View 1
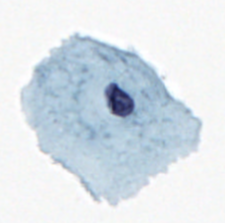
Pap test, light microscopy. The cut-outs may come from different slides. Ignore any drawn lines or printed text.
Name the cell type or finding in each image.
This shows intermediate squamous cell(s).
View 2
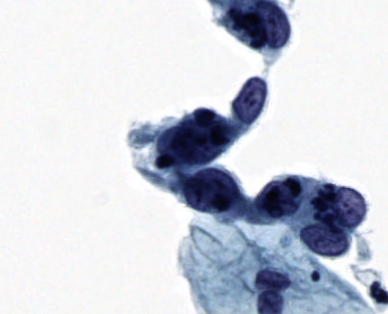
HSIL. Category: epithelial cell abnormality, squamous.
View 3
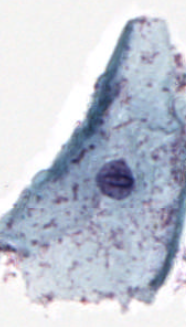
This shows intermediate squamous cell(s).
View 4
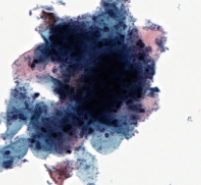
Shift in flora suggestive of bacterial vaginosis.
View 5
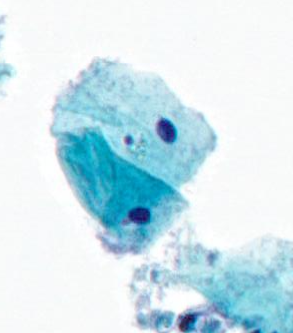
This shows superficial squamous cell(s).
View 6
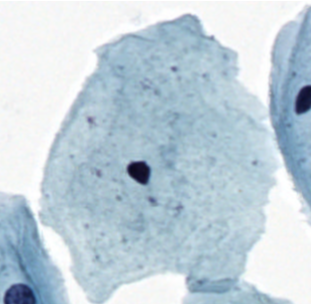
Interpretation: superficial squamous cell(s).